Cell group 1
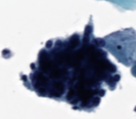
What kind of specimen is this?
Cervical Pap test under the microscope.
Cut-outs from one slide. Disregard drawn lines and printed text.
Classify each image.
Endocervical glandular cell(s). Category: normal cellular component.
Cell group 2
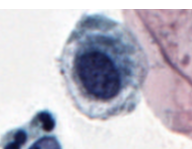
Seen here: ASC-H (category: epithelial cell abnormality, squamous).
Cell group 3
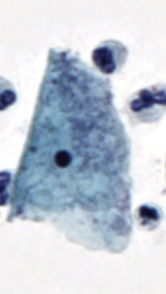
Seen here: superficial squamous cell(s) (category: normal cellular component).